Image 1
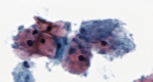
Cervical Pap test under the microscope.
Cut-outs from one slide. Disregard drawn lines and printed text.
Interpretation: Gardnerella vaginalis (shift in flora suggestive of bacterial vaginosis).
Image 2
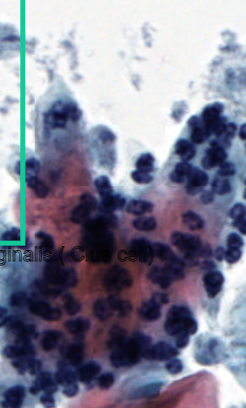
This shows polymorphonuclear neutrophil(s).
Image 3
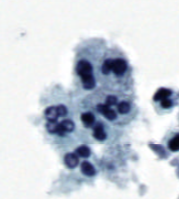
Interpretation: polymorphonuclear neutrophil(s).